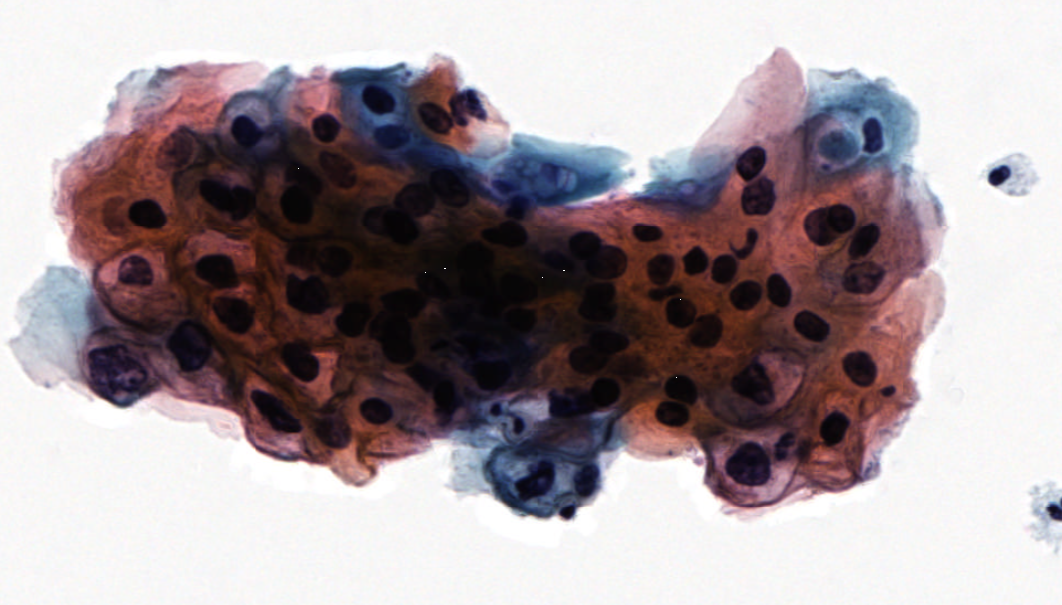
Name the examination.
Papanicolaou-stained cervical cytology.
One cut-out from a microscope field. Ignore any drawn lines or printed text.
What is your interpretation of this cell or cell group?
This shows LSIL.